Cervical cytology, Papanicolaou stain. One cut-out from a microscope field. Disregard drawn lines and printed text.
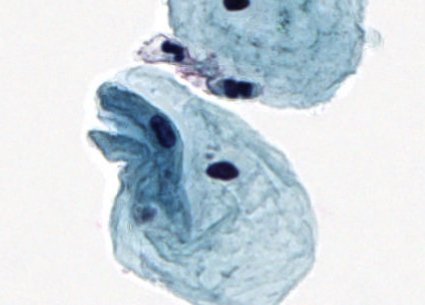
Seen here: intermediate squamous cell(s) (category: normal cellular component).